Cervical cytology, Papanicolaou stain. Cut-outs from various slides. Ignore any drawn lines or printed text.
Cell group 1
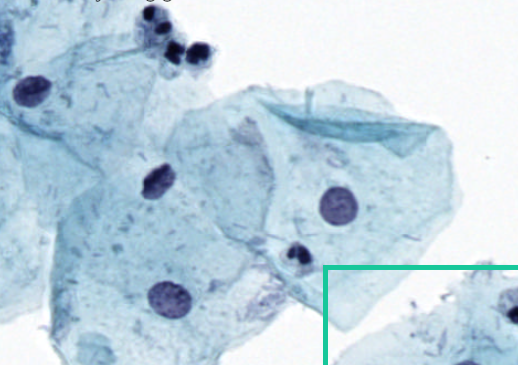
Intermediate squamous cell(s).
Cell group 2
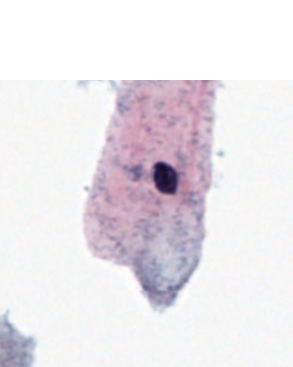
The finding here is superficial squamous cell(s).
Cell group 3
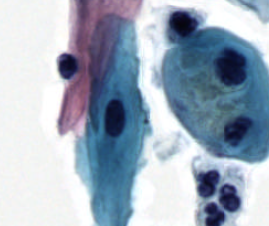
This shows intermediate squamous cell(s).
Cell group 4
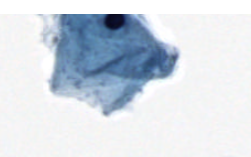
Superficial squamous cell(s). Category: normal cellular component.
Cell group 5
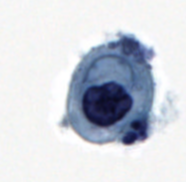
The finding here is atypical squamous cells, cannot exclude HSIL (ASC-H).
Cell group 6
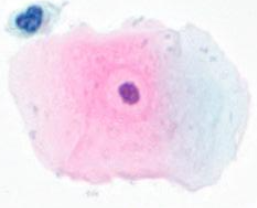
Interpretation: superficial squamous cell(s).
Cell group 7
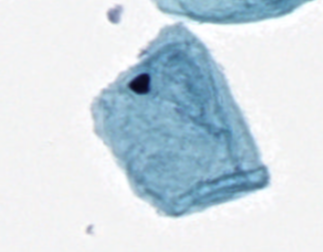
Seen here: superficial squamous cell(s) (category: normal cellular component).
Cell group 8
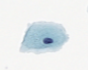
Superficial squamous cell(s).